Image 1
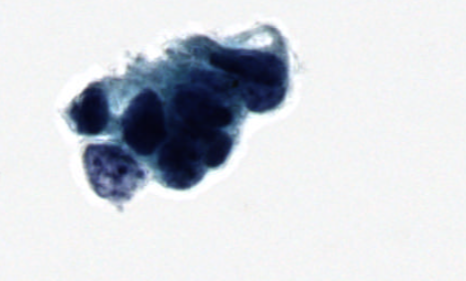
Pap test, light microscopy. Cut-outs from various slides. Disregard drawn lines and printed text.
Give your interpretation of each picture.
Endocervical glandular cell(s).
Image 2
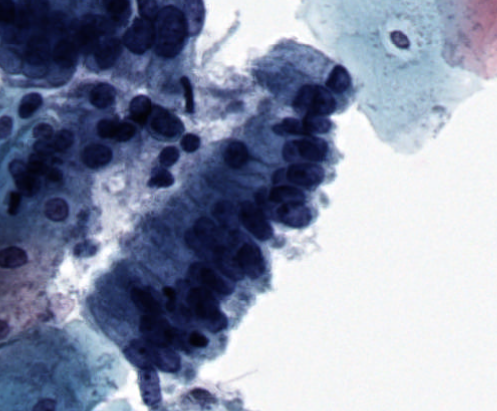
Endocervical glandular cell(s).
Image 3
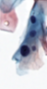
Interpretation: LSIL.
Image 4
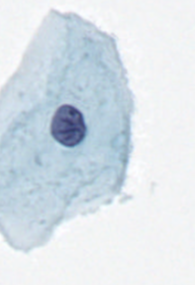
Intermediate squamous cell(s). Category: normal cellular component.
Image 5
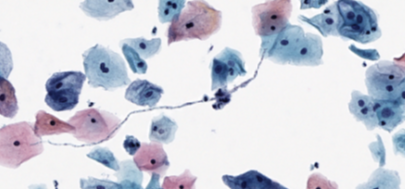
Read as fungal organisms morphologically consistent with Candida spp.
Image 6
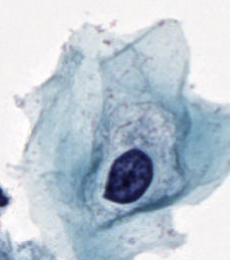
The finding here is LSIL.